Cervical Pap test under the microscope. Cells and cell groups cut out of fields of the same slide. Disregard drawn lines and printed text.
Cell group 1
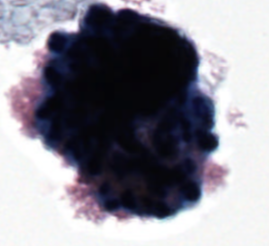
This shows endometrial cells.
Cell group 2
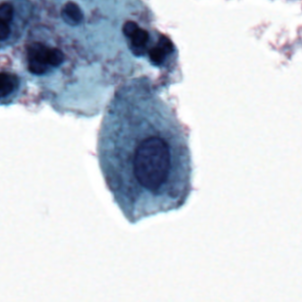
Read as Gardnerella vaginalis (shift in flora suggestive of bacterial vaginosis).
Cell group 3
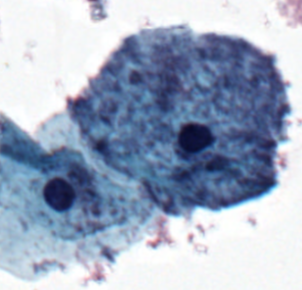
Gardnerella vaginalis (shift in flora suggestive of bacterial vaginosis). Category: organism.
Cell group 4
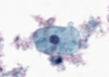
This shows intermediate squamous cell(s).
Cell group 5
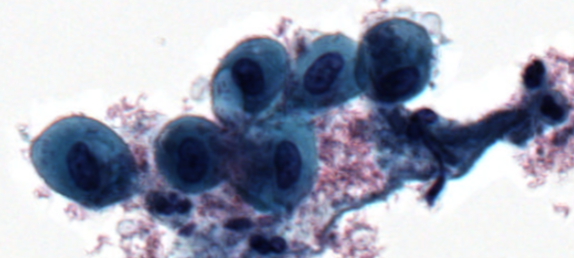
This shows parabasal cell(s).